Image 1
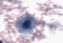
Pap test, light microscopy.
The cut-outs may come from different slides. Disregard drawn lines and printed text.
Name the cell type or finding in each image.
Seen here: squamous metaplasia (category: non-neoplastic finding).
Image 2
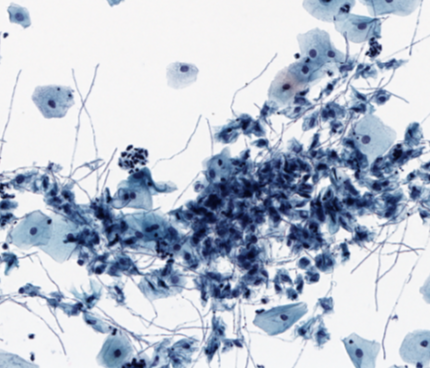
Read as fungal organisms morphologically consistent with Candida spp.
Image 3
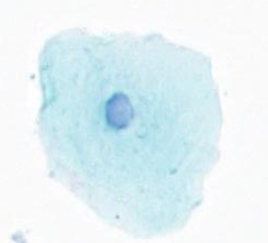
Seen here: intermediate squamous cell(s) (category: normal cellular component).
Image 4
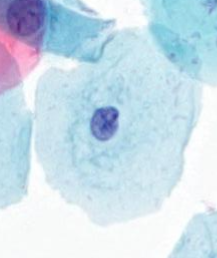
Interpretation: intermediate squamous cell(s).